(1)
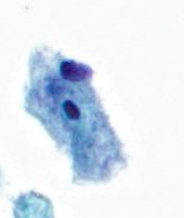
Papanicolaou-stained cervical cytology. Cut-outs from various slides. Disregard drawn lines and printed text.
Shift in flora suggestive of bacterial vaginosis. Category: organism.
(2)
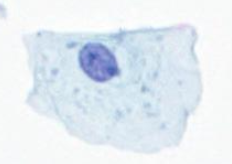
This shows intermediate squamous cell(s).
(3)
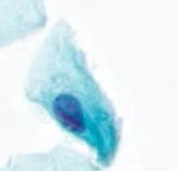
Interpretation: squamous metaplasia.
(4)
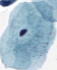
The finding here is superficial squamous cell(s).
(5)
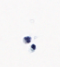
The finding here is polymorphonuclear neutrophil(s).